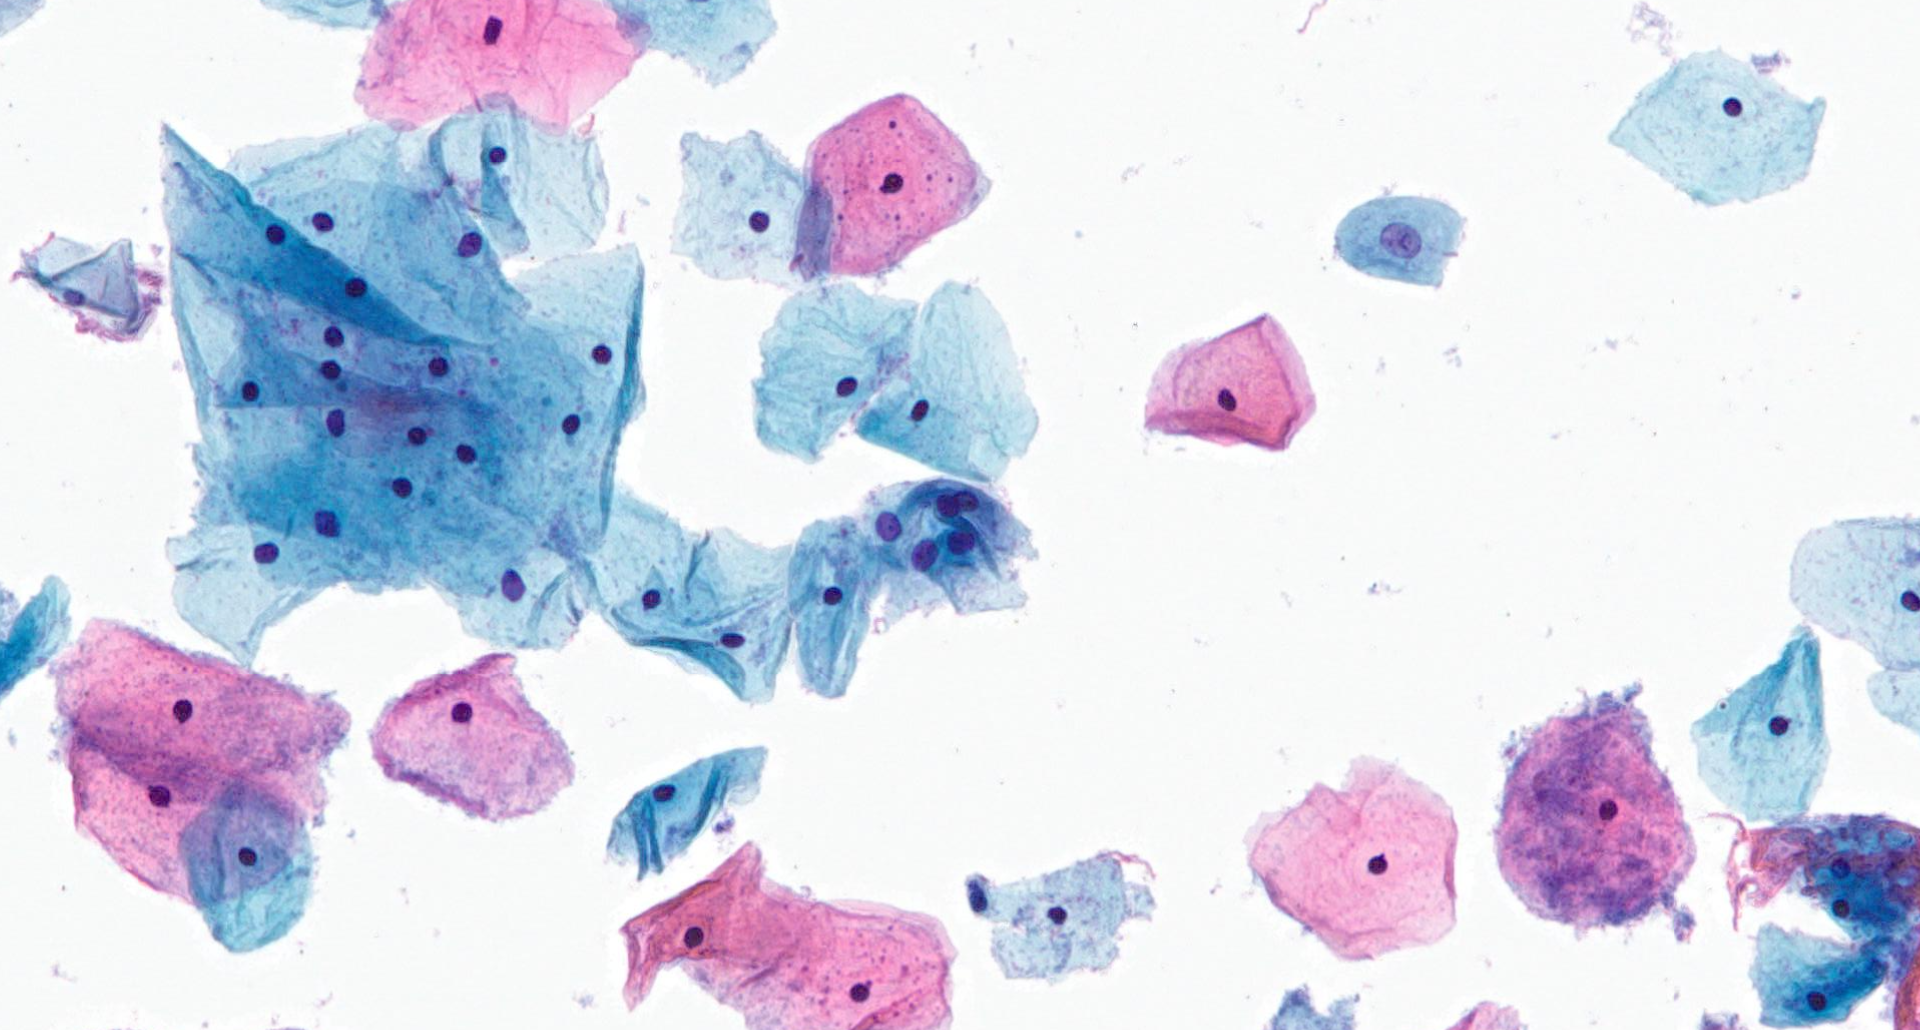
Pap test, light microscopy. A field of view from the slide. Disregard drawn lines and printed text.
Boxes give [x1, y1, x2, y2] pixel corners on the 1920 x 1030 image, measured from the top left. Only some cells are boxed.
Squamous metaplasia at [847, 463, 1069, 635]
Superficial squamous cell(s) at [1233, 743, 1472, 981]
Squamous metaplasia at [1297, 155, 1481, 301]
Shift in flora suggestive of bacterial vaginosis at [1483, 657, 1710, 953]
Superficial squamous cell(s) at [1585, 29, 1848, 233]